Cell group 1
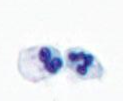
Gynecologic cytology (Pap test).
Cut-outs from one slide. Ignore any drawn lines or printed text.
{"finding": "neutrophil(s)"}
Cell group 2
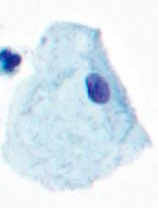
{"finding": "intermediate squamous cell(s)", "category": "normal cellular component"}
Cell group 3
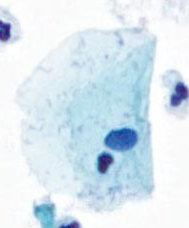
{"finding": "intermediate squamous cell(s)", "category": "normal cellular component"}
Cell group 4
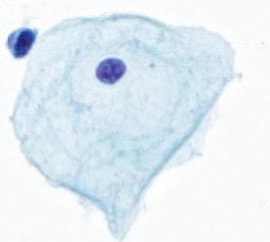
{"finding": "intermediate squamous cell(s)", "category": "normal cellular component"}
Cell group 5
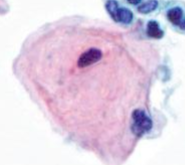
{"finding": "superficial squamous cell(s)", "category": "normal cellular component"}
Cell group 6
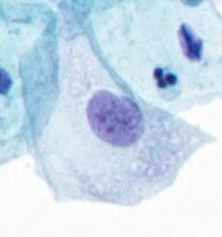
{"finding": "ASC-US", "category": "epithelial cell abnormality, squamous"}
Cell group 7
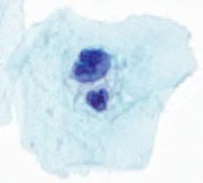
{"finding": "intermediate squamous cell(s)", "category": "normal cellular component"}
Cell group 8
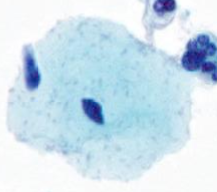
{"finding": "intermediate squamous cell(s)", "category": "normal cellular component"}